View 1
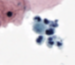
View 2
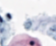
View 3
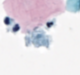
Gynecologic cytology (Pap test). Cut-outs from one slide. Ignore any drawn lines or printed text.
View 1: Trichomonas vaginalis
View 2: Trichomonas vaginalis
View 3: Trichomonas vaginalis